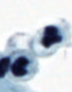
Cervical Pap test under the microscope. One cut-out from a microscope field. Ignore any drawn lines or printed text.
{"finding": "neutrophil(s)"}